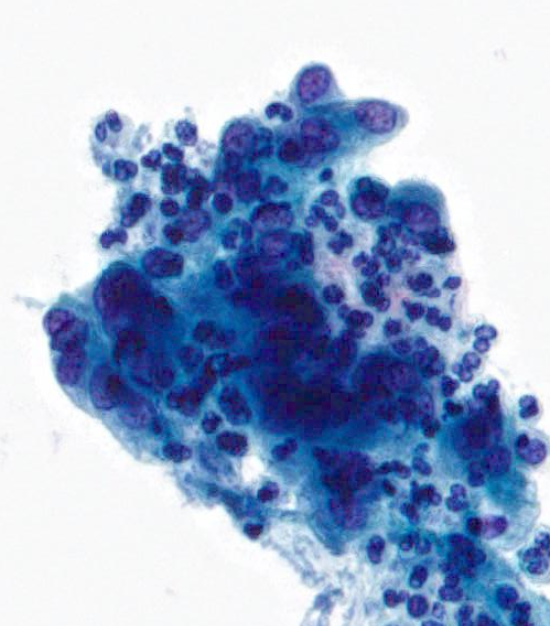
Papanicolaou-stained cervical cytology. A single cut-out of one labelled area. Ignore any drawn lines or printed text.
Seen here: cell(s) infected with herpes simplex virus (HSV) (category: organism).